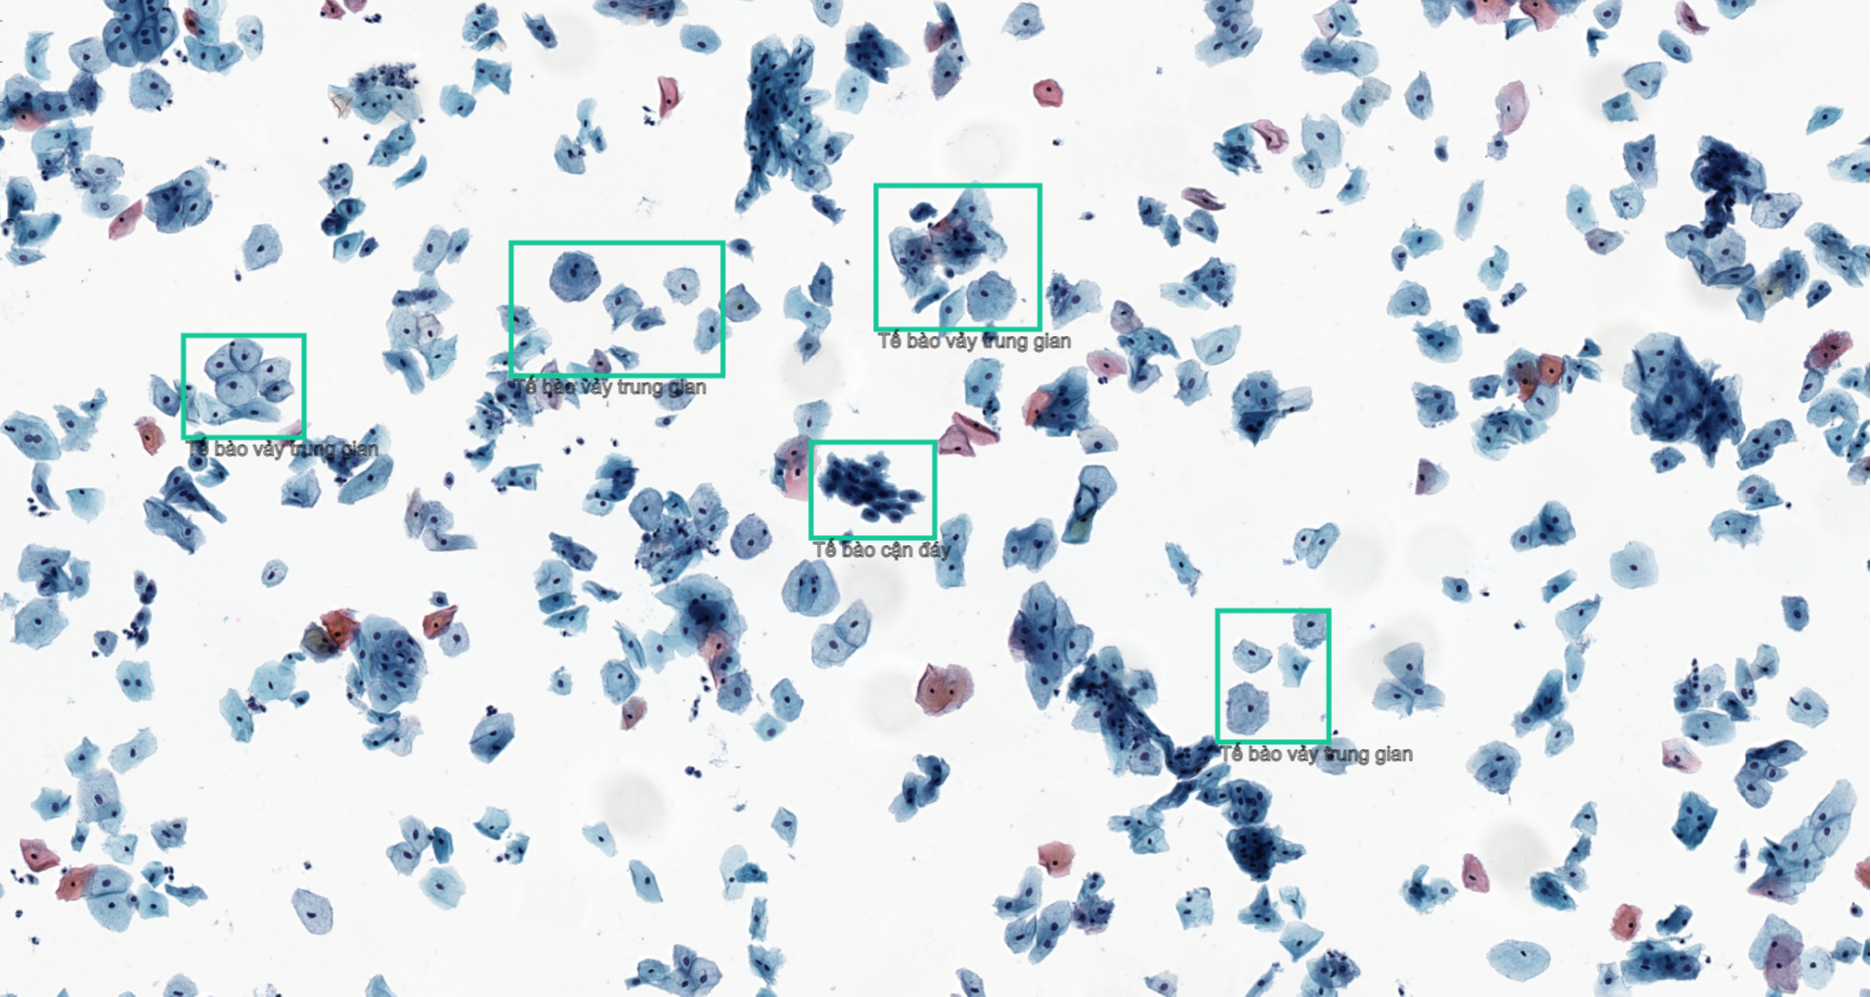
Gynecologic cytology (Pap test).
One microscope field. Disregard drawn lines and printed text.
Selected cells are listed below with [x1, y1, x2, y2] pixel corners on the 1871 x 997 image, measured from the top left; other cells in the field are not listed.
Superficial squamous cell(s) at [14, 831, 102, 922]
Intermediate squamous cell(s) at [184, 336, 305, 438]
Superficial squamous cell(s) at [909, 648, 979, 722]
Superficial squamous cell(s) at [1218, 611, 1329, 743]